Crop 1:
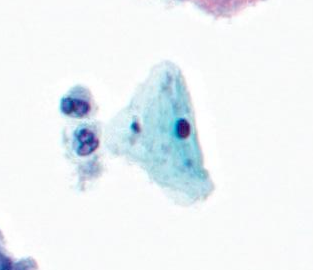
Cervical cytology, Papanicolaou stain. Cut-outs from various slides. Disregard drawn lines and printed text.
Superficial squamous cell(s). Category: normal cellular component.
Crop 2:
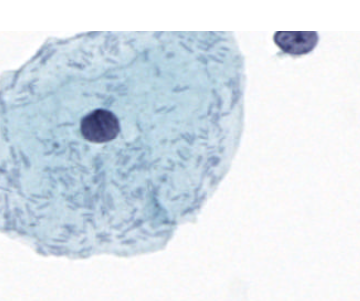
Intermediate squamous cell(s). Category: normal cellular component.
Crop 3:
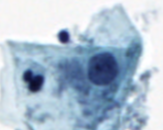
This shows intermediate squamous cell(s).
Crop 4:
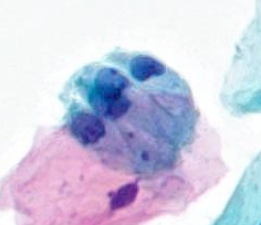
Interpretation: endocervical cell(s).
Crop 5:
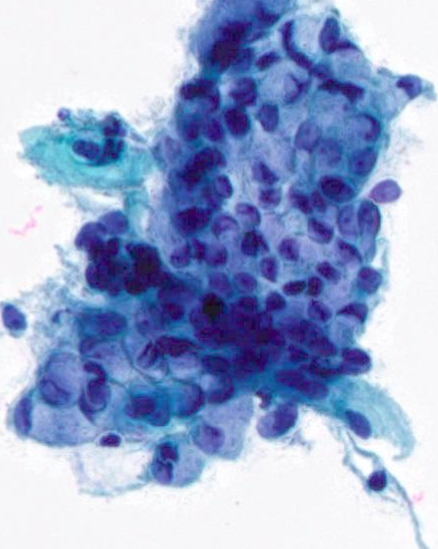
Endocervical cell(s).
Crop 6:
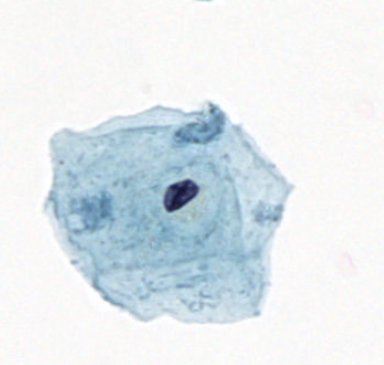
The finding here is intermediate squamous cell(s).
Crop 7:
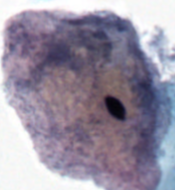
Superficial squamous cell(s).
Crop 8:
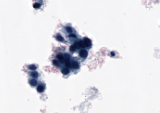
ASC-H.